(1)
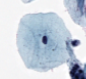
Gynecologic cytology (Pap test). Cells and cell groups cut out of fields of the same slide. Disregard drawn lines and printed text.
Intermediate squamous cell(s). Category: normal cellular component.
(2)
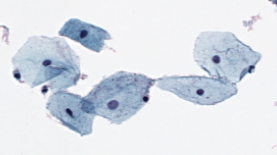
Seen here: intermediate squamous cell(s) (category: normal cellular component).
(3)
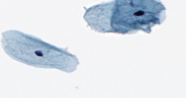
The finding here is intermediate squamous cell(s).
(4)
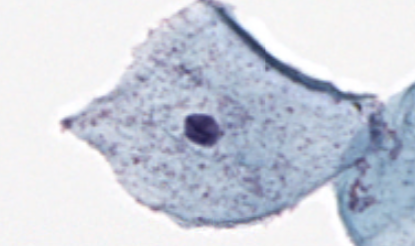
Intermediate squamous cell(s).
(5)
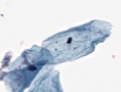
Intermediate squamous cell(s).